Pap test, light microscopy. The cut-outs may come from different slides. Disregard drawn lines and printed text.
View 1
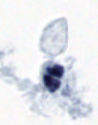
Finding: polymorphonuclear neutrophil(s)
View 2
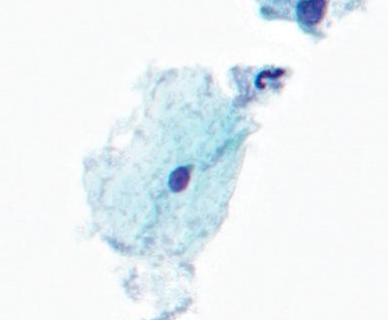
Finding: intermediate squamous cell(s)
Category: normal cellular component
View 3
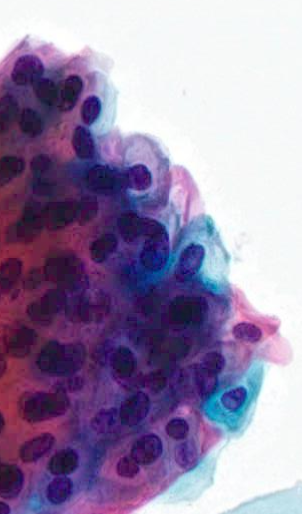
Finding: atypical squamous cells of undetermined significance (ASC-US)
Category: epithelial cell abnormality, squamous
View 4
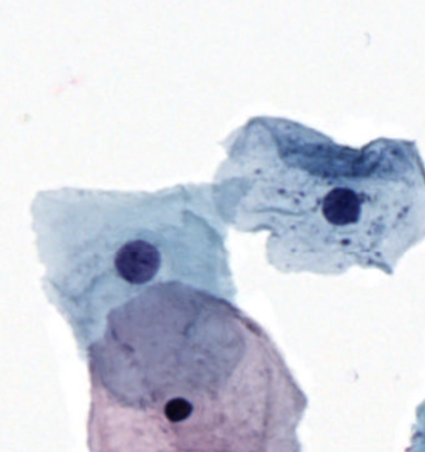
Finding: intermediate squamous cell(s)
Category: normal cellular component
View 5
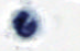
Finding: polymorphonuclear neutrophil(s)